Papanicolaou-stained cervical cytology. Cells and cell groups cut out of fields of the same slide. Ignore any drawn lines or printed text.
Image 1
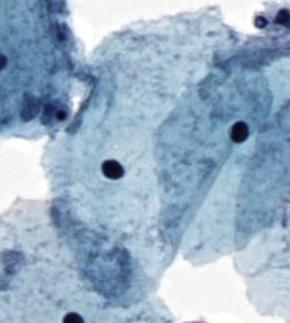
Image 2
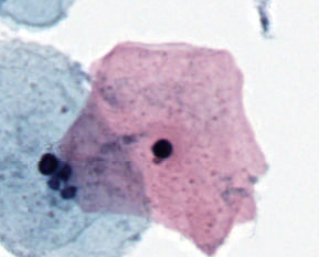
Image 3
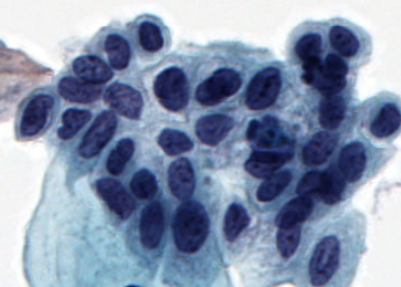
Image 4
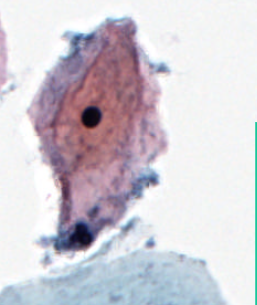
Image 1: shift in flora suggestive of bacterial vaginosis
Image 2: superficial squamous cell(s)
Image 3: HSIL
Image 4: superficial squamous cell(s)